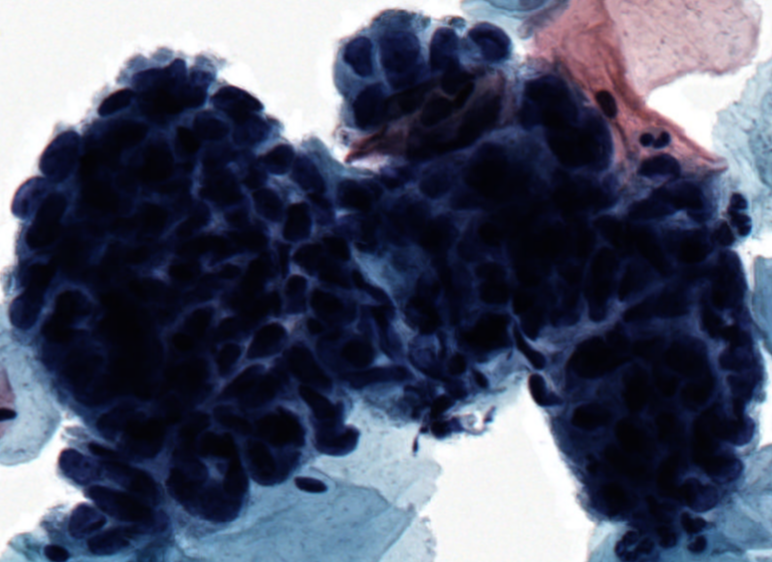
Pap test, light microscopy.
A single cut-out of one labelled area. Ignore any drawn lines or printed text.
Finding: adenocarcinoma in situ (AIS)
Category: epithelial cell abnormality, glandular